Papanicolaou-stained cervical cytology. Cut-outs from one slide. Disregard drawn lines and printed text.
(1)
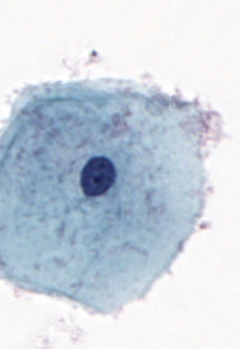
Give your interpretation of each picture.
Intermediate squamous cell(s). Category: normal cellular component.
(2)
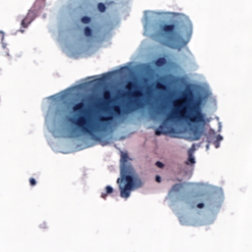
Read as intermediate squamous cell(s).
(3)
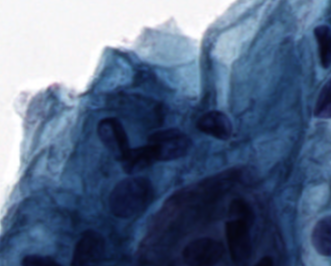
Interpretation: intermediate squamous cell(s).
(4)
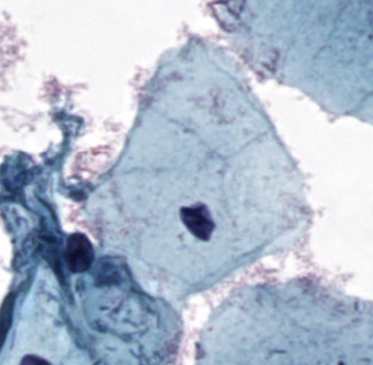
Intermediate squamous cell(s).